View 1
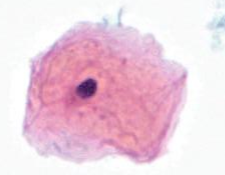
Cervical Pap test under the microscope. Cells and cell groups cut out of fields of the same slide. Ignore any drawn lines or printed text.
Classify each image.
Read as superficial squamous cell(s).
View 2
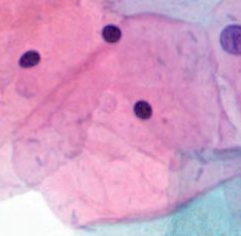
Interpretation: superficial squamous cell(s).
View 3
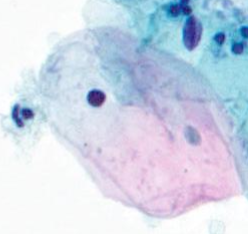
Seen here: superficial squamous cell(s) (category: normal cellular component).
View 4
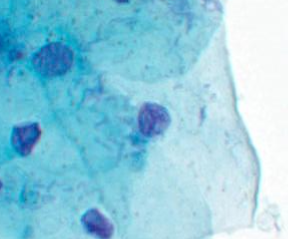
Read as intermediate squamous cell(s).
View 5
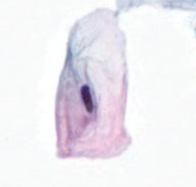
This shows superficial squamous cell(s).
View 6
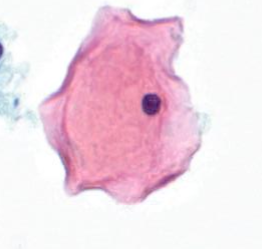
Seen here: superficial squamous cell(s) (category: normal cellular component).
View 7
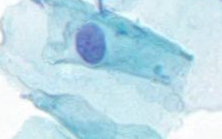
Intermediate squamous cell(s).
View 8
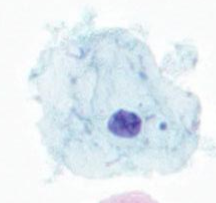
This shows intermediate squamous cell(s).